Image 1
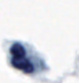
Cervical Pap test under the microscope.
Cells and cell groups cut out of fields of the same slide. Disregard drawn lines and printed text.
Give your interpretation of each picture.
This shows polymorphonuclear neutrophil(s).
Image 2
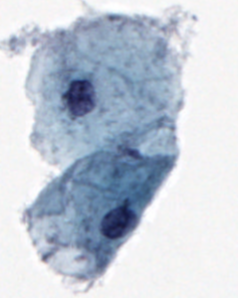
This shows intermediate squamous cell(s).
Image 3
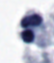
Polymorphonuclear neutrophil(s).
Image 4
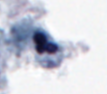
The finding here is polymorphonuclear neutrophil(s).